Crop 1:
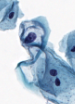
Pap test, light microscopy.
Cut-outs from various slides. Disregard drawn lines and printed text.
{"finding": "LSIL", "category": "epithelial cell abnormality, squamous"}
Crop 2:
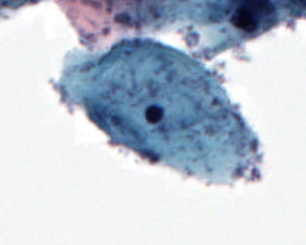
{"finding": "Gardnerella vaginalis", "category": "organism"}
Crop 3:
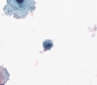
{"finding": "Trichomonas vaginalis", "category": "organism"}
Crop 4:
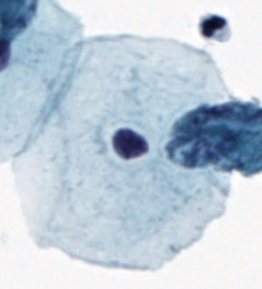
{"finding": "intermediate squamous cell(s)", "category": "normal cellular component"}